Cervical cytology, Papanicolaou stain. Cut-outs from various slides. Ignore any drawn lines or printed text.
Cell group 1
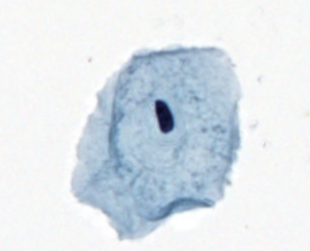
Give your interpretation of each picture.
Read as superficial squamous cell(s).
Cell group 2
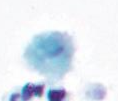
Trichomonas vaginalis.
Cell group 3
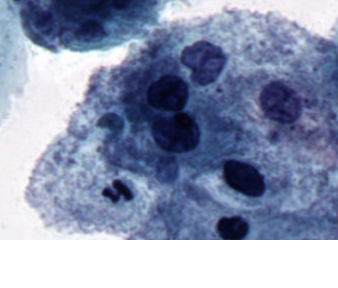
This shows Gardnerella vaginalis (shift in flora suggestive of bacterial vaginosis).
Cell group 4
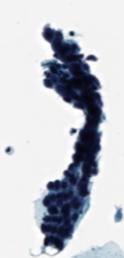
The finding here is endometrial cells.